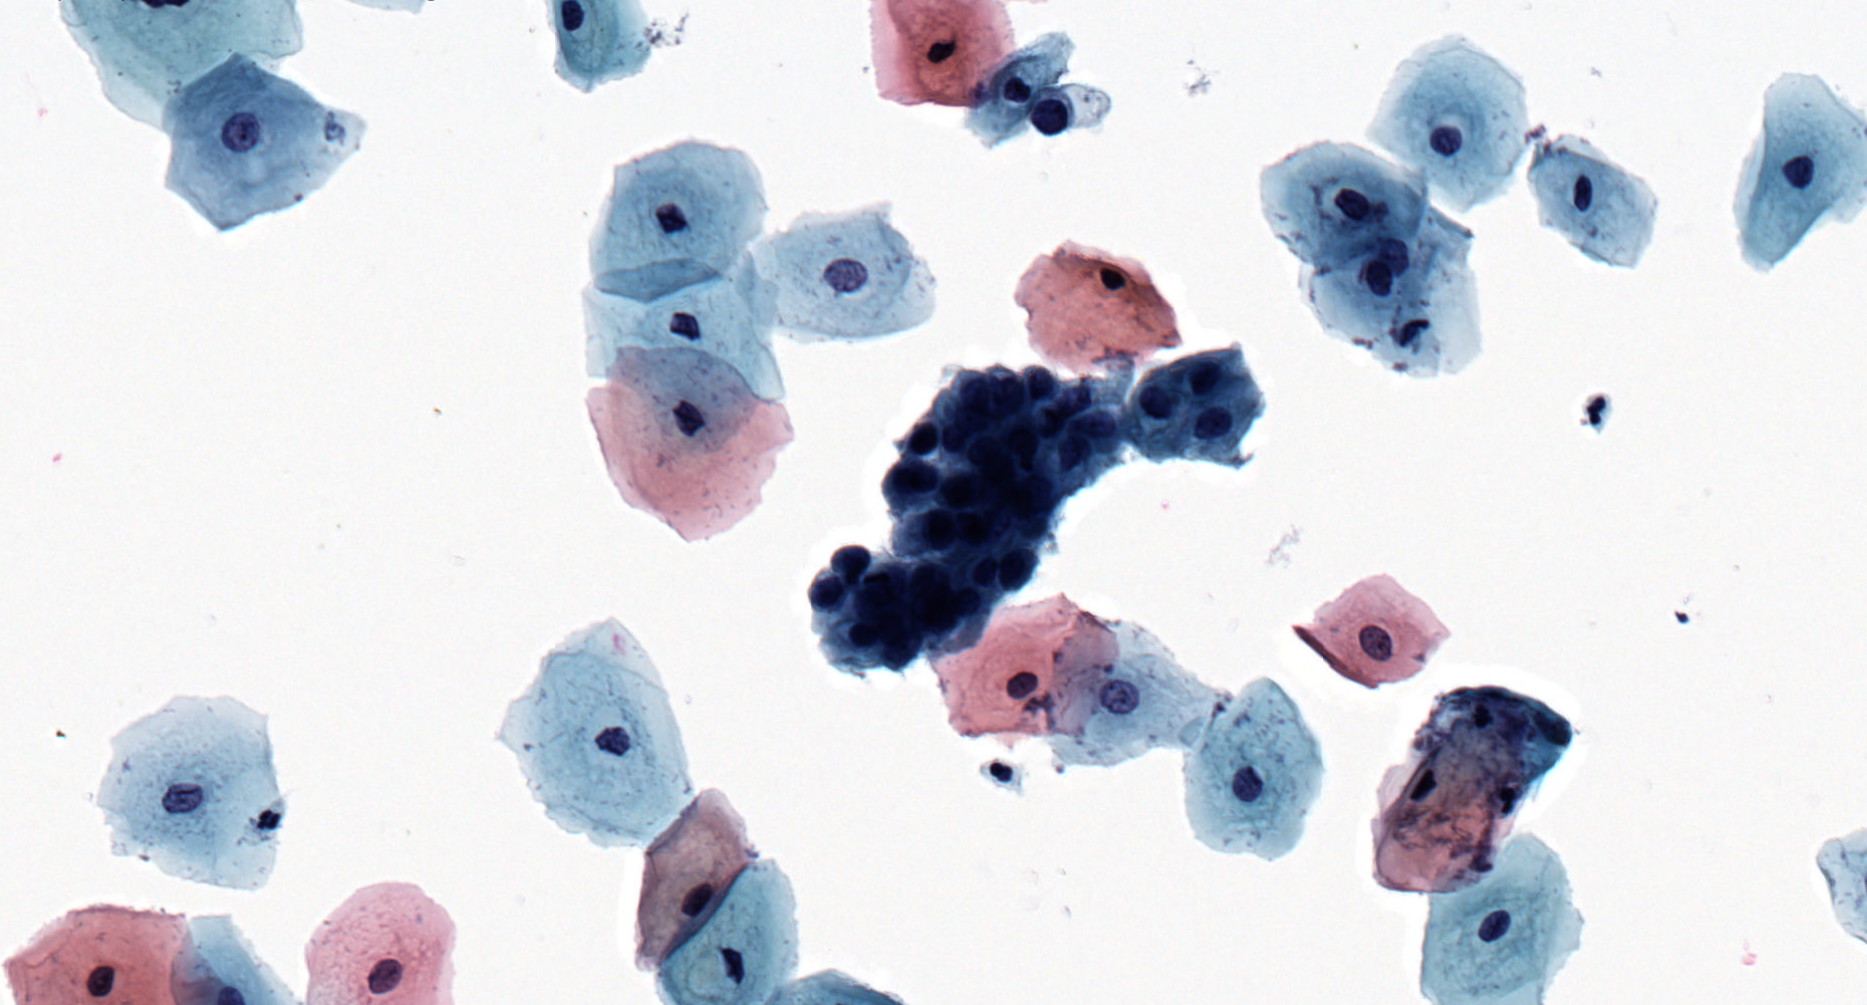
Papanicolaou-stained cervical cytology.
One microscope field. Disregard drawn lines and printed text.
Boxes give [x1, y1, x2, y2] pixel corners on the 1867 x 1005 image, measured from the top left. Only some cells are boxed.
1. High-grade squamous intraepithelial lesion (HSIL): [764, 337, 1281, 673]
2. ASC-H: [800, 347, 1119, 673]
3. Superficial squamous cell(s): [947, 207, 1218, 403]